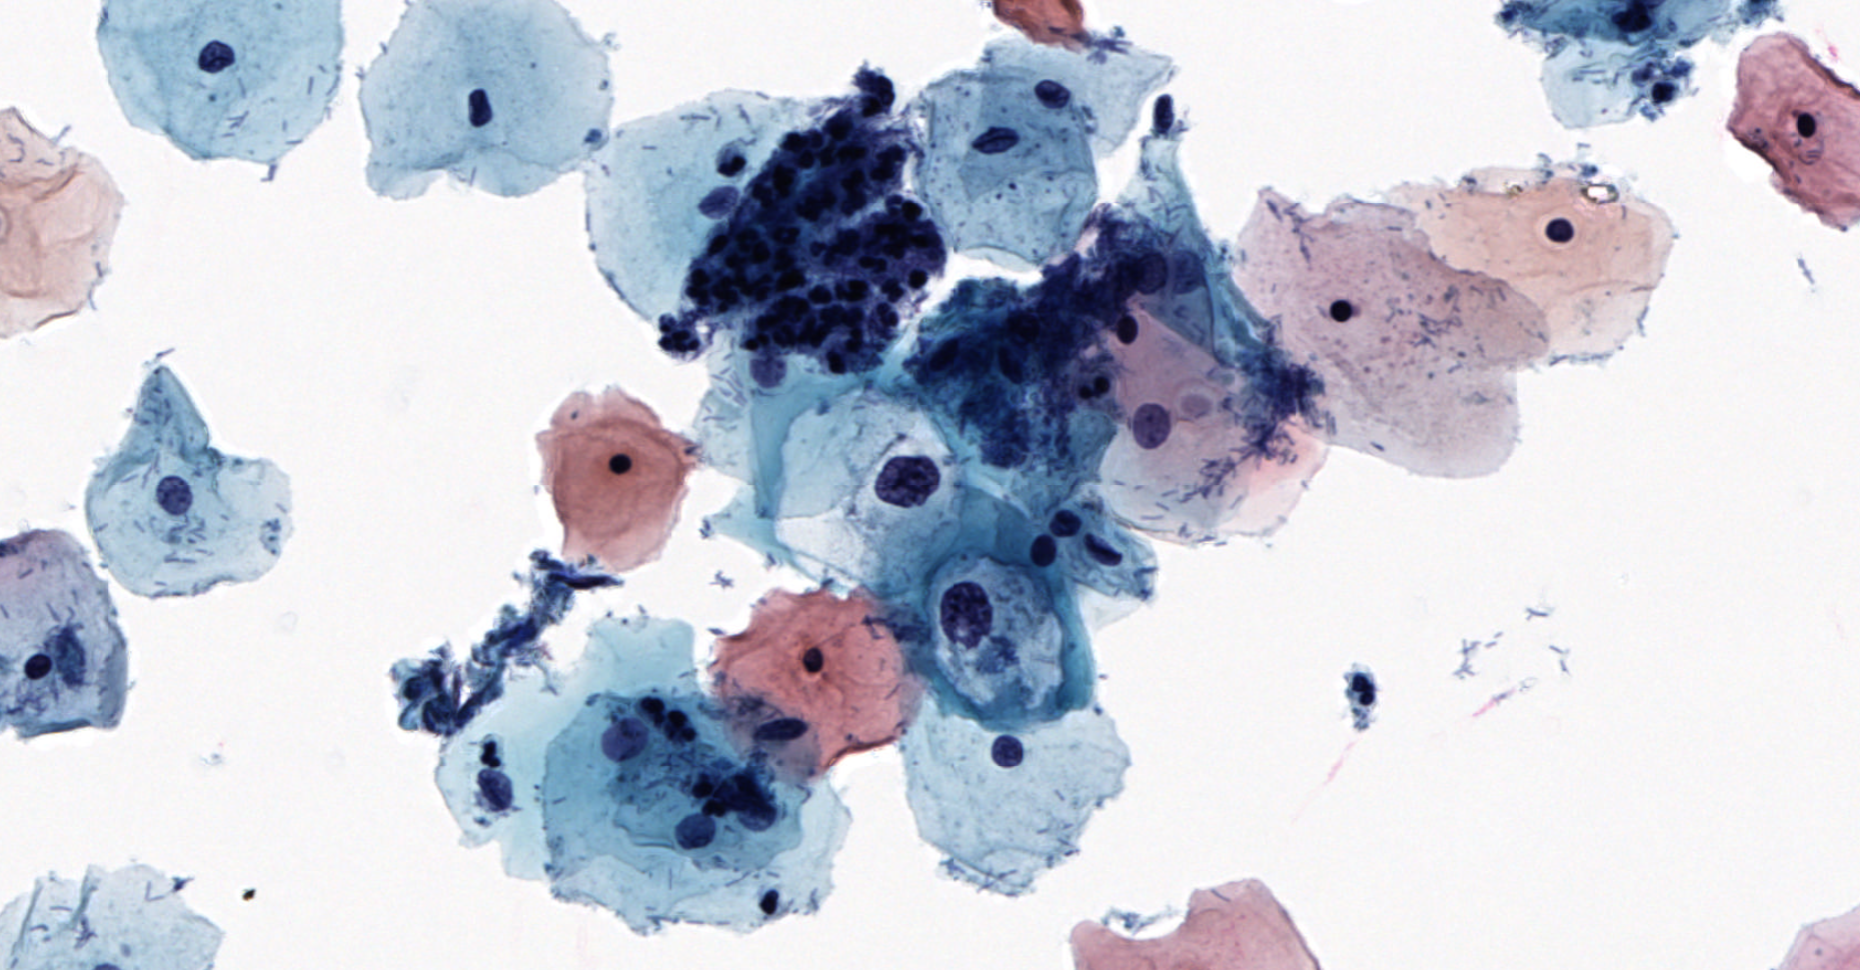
Papanicolaou-stained cervical cytology.
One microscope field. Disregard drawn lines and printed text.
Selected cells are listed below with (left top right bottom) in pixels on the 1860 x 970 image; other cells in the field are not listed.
- (699 289 1171 757): low-grade squamous intraepithelial lesion (LSIL)